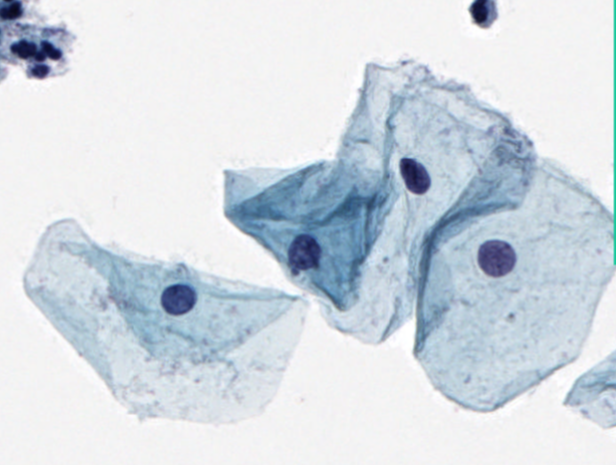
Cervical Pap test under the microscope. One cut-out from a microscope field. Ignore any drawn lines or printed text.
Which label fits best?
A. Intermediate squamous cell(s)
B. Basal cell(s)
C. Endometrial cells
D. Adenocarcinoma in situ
A. Intermediate squamous cell(s)